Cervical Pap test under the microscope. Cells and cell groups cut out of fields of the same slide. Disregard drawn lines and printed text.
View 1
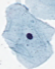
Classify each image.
Interpretation: superficial squamous cell(s).
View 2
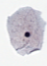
Superficial squamous cell(s). Category: normal cellular component.
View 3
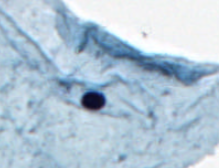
Superficial squamous cell(s).
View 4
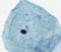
Superficial squamous cell(s).